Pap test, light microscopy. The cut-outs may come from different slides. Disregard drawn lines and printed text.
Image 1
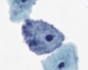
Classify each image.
The finding here is Gardnerella vaginalis.
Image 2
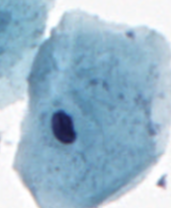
Superficial squamous cell(s).
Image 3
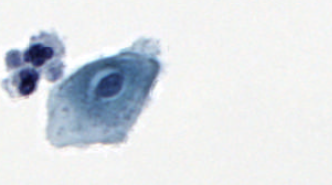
Read as Gardnerella vaginalis.